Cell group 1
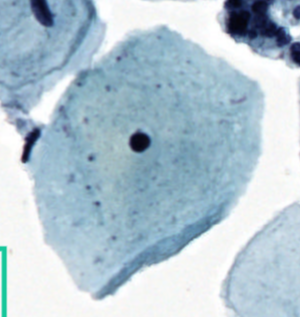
Cervical cytology, Papanicolaou stain.
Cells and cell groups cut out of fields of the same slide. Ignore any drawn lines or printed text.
Seen here: superficial squamous cell(s) (category: normal cellular component).
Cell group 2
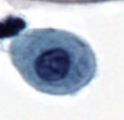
This shows squamous metaplasia.
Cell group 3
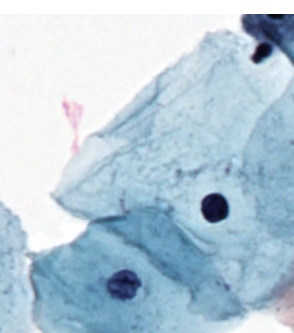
This shows intermediate squamous cell(s).
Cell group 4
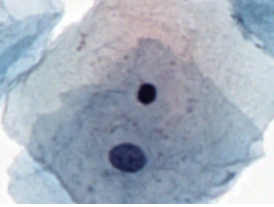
Intermediate squamous cell(s).